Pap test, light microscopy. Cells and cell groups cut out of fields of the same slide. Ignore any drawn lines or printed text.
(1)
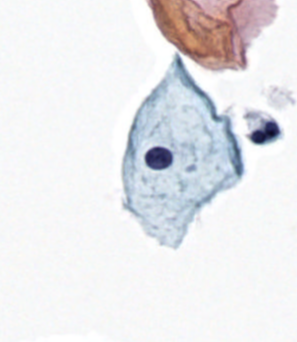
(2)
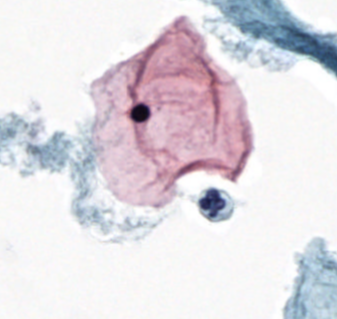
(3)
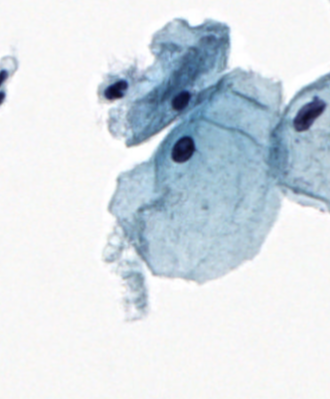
{"image_1": "intermediate squamous cell(s)", "image_2": "superficial squamous cell(s)", "image_3": "intermediate squamous cell(s)"}